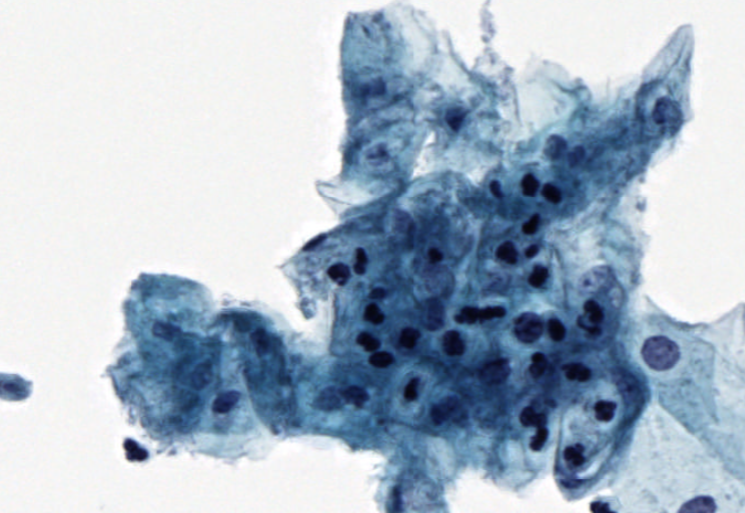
Pap test, light microscopy.
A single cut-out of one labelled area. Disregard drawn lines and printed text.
The finding here is intermediate squamous cell(s).